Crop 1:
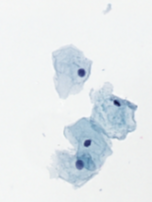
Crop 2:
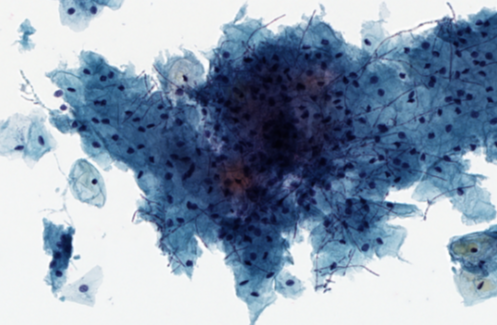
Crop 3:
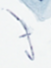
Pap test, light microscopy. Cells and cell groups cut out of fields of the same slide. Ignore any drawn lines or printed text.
Crop 1: superficial squamous cell(s)
Crop 2: fungal organisms morphologically consistent with Candida spp.
Crop 3: fungal organisms morphologically consistent with Candida spp.